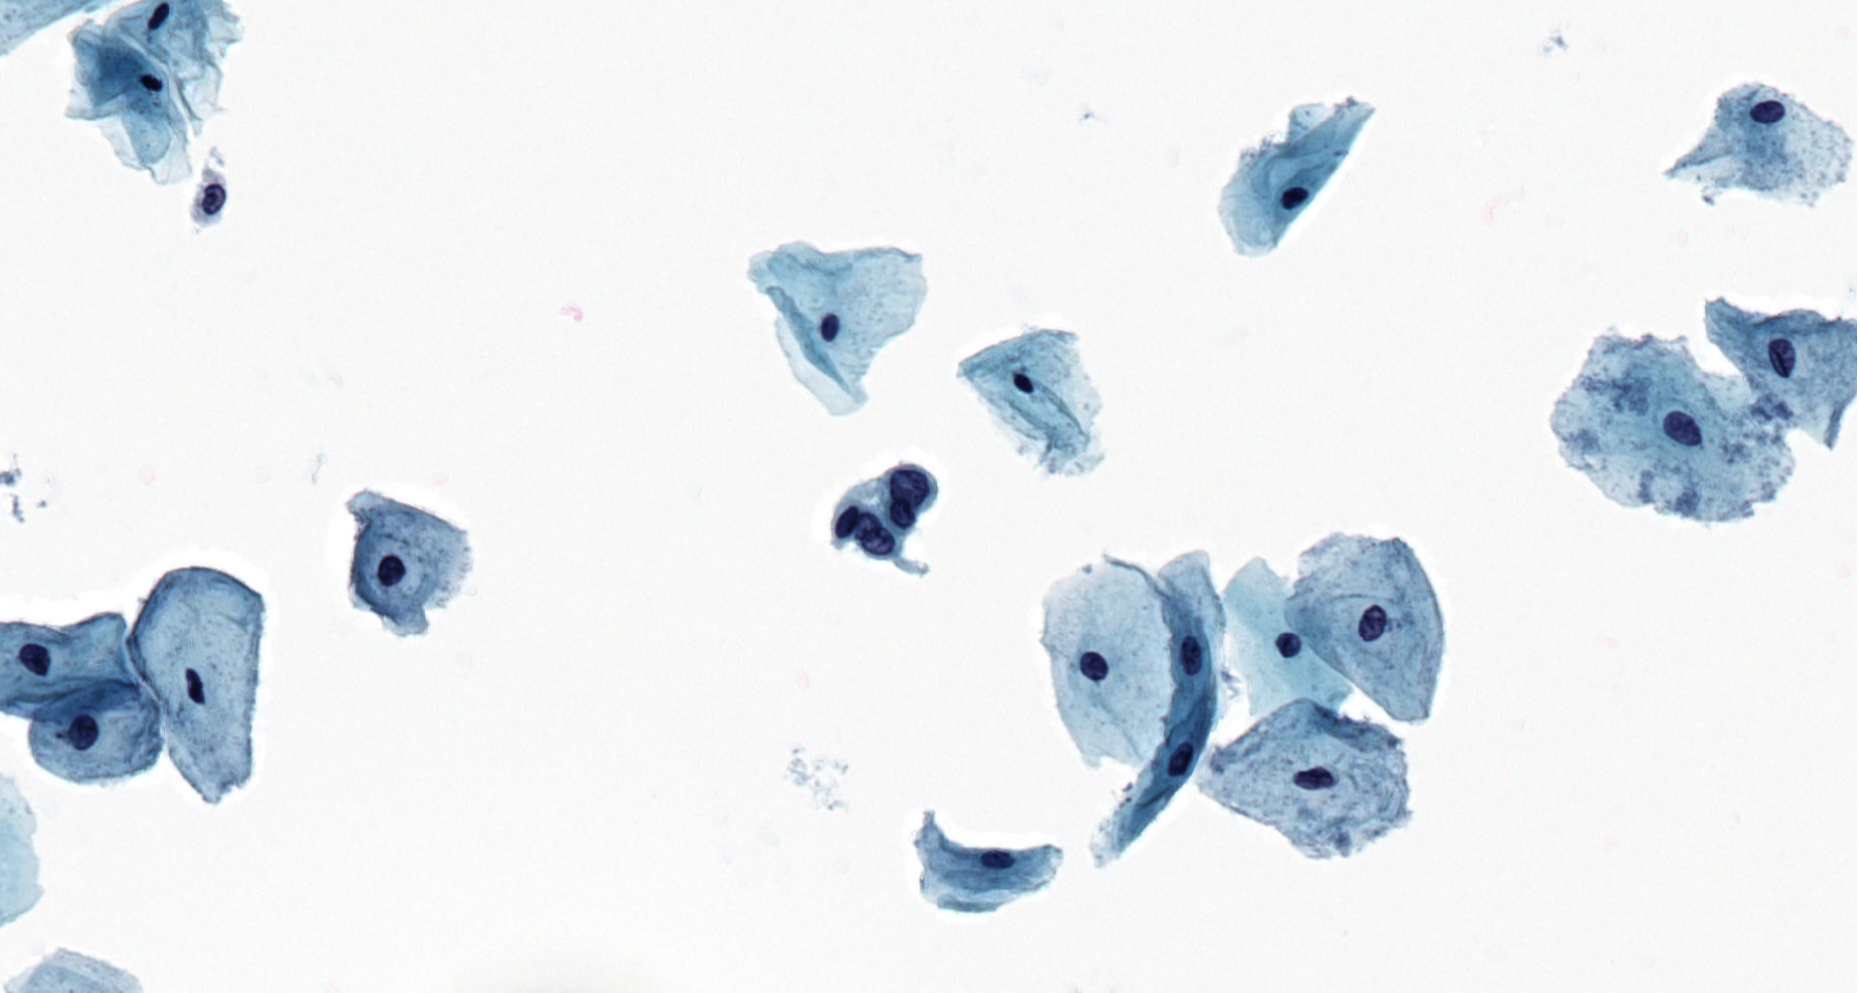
Papanicolaou-stained cervical cytology.
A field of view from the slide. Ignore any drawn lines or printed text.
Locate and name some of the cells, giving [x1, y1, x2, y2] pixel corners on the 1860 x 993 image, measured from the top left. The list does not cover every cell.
1. Intermediate squamous cell(s): [0, 526, 312, 821]
2. Intermediate squamous cell(s): [330, 456, 473, 652]
3. Superficial squamous cell(s): [692, 187, 959, 427]
4. Intermediate squamous cell(s): [1033, 512, 1452, 856]
5. Intermediate squamous cell(s): [1500, 261, 1859, 539]